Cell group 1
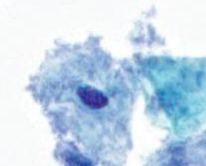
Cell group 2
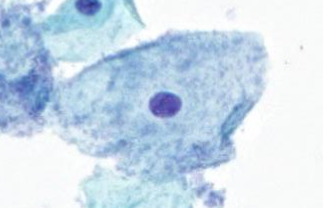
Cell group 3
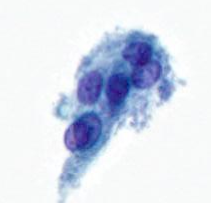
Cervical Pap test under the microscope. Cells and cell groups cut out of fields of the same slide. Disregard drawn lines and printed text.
Cell group 1: Gardnerella vaginalis
Cell group 2: Gardnerella vaginalis
Cell group 3: Gardnerella vaginalis